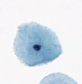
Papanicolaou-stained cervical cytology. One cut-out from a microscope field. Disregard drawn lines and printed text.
Seen here: intermediate squamous cell(s) (category: normal cellular component).